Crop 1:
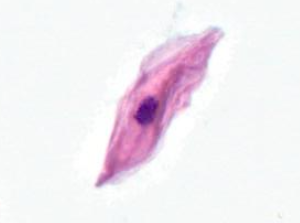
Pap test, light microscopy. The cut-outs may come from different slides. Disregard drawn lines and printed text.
{"finding": "superficial squamous cell(s)", "category": "normal cellular component"}
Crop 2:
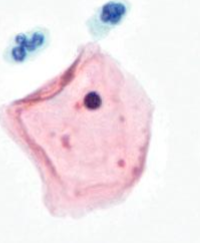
{"finding": "superficial squamous cell(s)", "category": "normal cellular component"}
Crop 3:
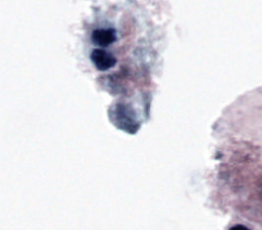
{"finding": "Trichomonas vaginalis", "category": "organism"}